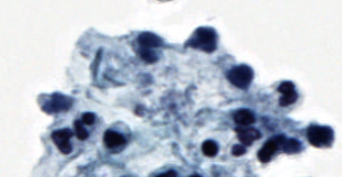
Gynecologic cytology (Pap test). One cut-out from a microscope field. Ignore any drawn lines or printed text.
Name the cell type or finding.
This shows polymorphonuclear neutrophil(s).